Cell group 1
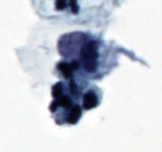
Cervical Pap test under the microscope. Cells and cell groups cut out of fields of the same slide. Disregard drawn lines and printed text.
Neutrophil(s).
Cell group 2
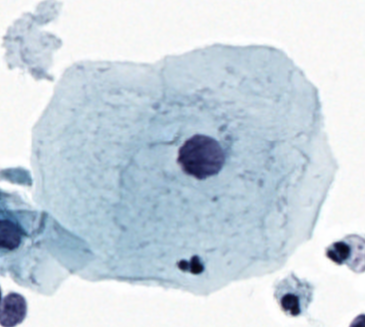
The finding here is intermediate squamous cell(s).